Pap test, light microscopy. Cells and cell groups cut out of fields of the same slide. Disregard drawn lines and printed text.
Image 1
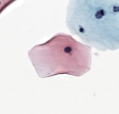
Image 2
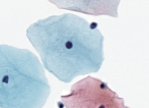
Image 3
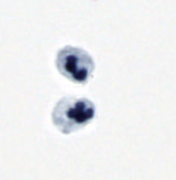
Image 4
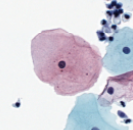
{"image_1": "superficial squamous cell(s)", "image_2": "superficial squamous cell(s)", "image_3": "neutrophil(s)", "image_4": "superficial squamous cell(s)"}